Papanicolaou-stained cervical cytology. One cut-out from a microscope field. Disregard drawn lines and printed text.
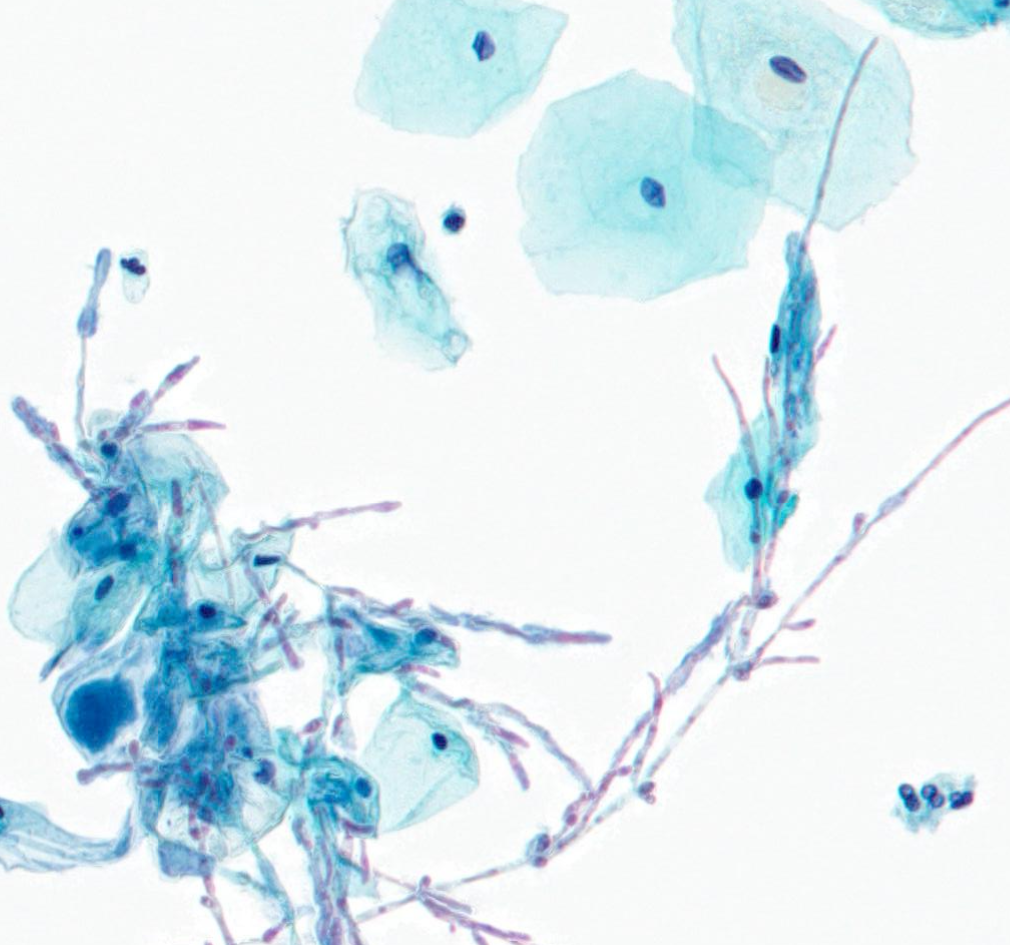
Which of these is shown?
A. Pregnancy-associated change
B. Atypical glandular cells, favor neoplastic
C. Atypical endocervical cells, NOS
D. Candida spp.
D. Candida spp.